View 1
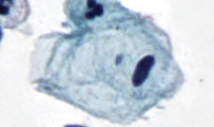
Papanicolaou-stained cervical cytology.
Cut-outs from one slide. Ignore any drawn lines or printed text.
Intermediate squamous cell(s). Category: normal cellular component.
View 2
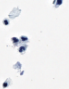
This shows polymorphonuclear neutrophil(s).
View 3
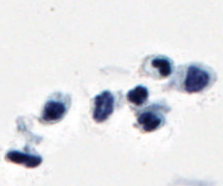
Polymorphonuclear neutrophil(s).
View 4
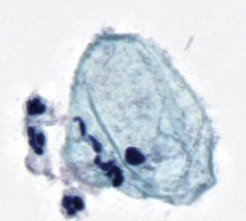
Read as intermediate squamous cell(s).
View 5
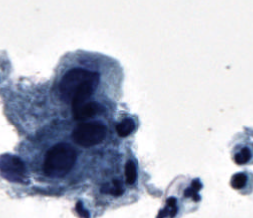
Squamous metaplasia. Category: non-neoplastic finding.